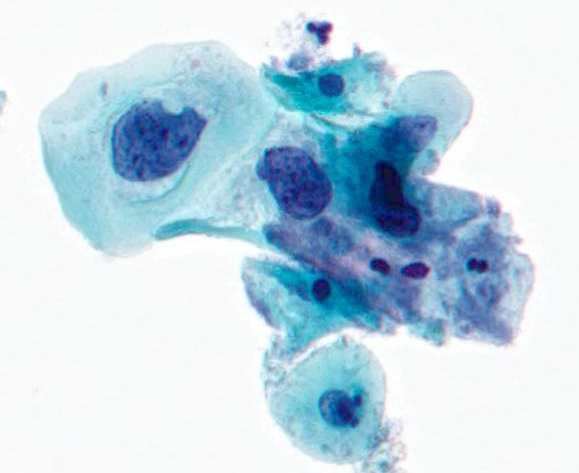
Pap test, light microscopy.
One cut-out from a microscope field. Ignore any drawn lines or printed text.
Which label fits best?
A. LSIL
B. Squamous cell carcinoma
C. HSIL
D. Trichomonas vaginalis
A. LSIL